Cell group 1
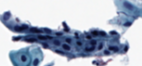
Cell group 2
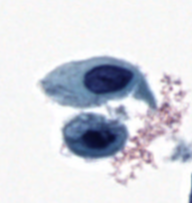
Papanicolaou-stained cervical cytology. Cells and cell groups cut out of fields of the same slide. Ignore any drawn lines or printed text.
Cell group 1: squamous metaplasia
Cell group 2: squamous metaplasia